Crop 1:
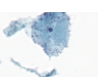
Cervical cytology, Papanicolaou stain.
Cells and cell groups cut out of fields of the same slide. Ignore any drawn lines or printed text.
Read as shift in flora suggestive of bacterial vaginosis.
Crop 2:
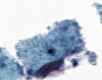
Shift in flora suggestive of bacterial vaginosis.
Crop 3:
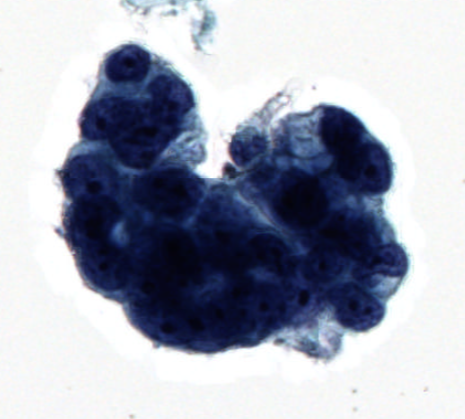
Atypical glandular cells, favor neoplastic. Category: epithelial cell abnormality, glandular.
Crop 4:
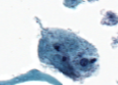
Seen here: shift in flora suggestive of bacterial vaginosis (category: organism).
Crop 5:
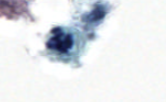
The finding here is neutrophil(s).